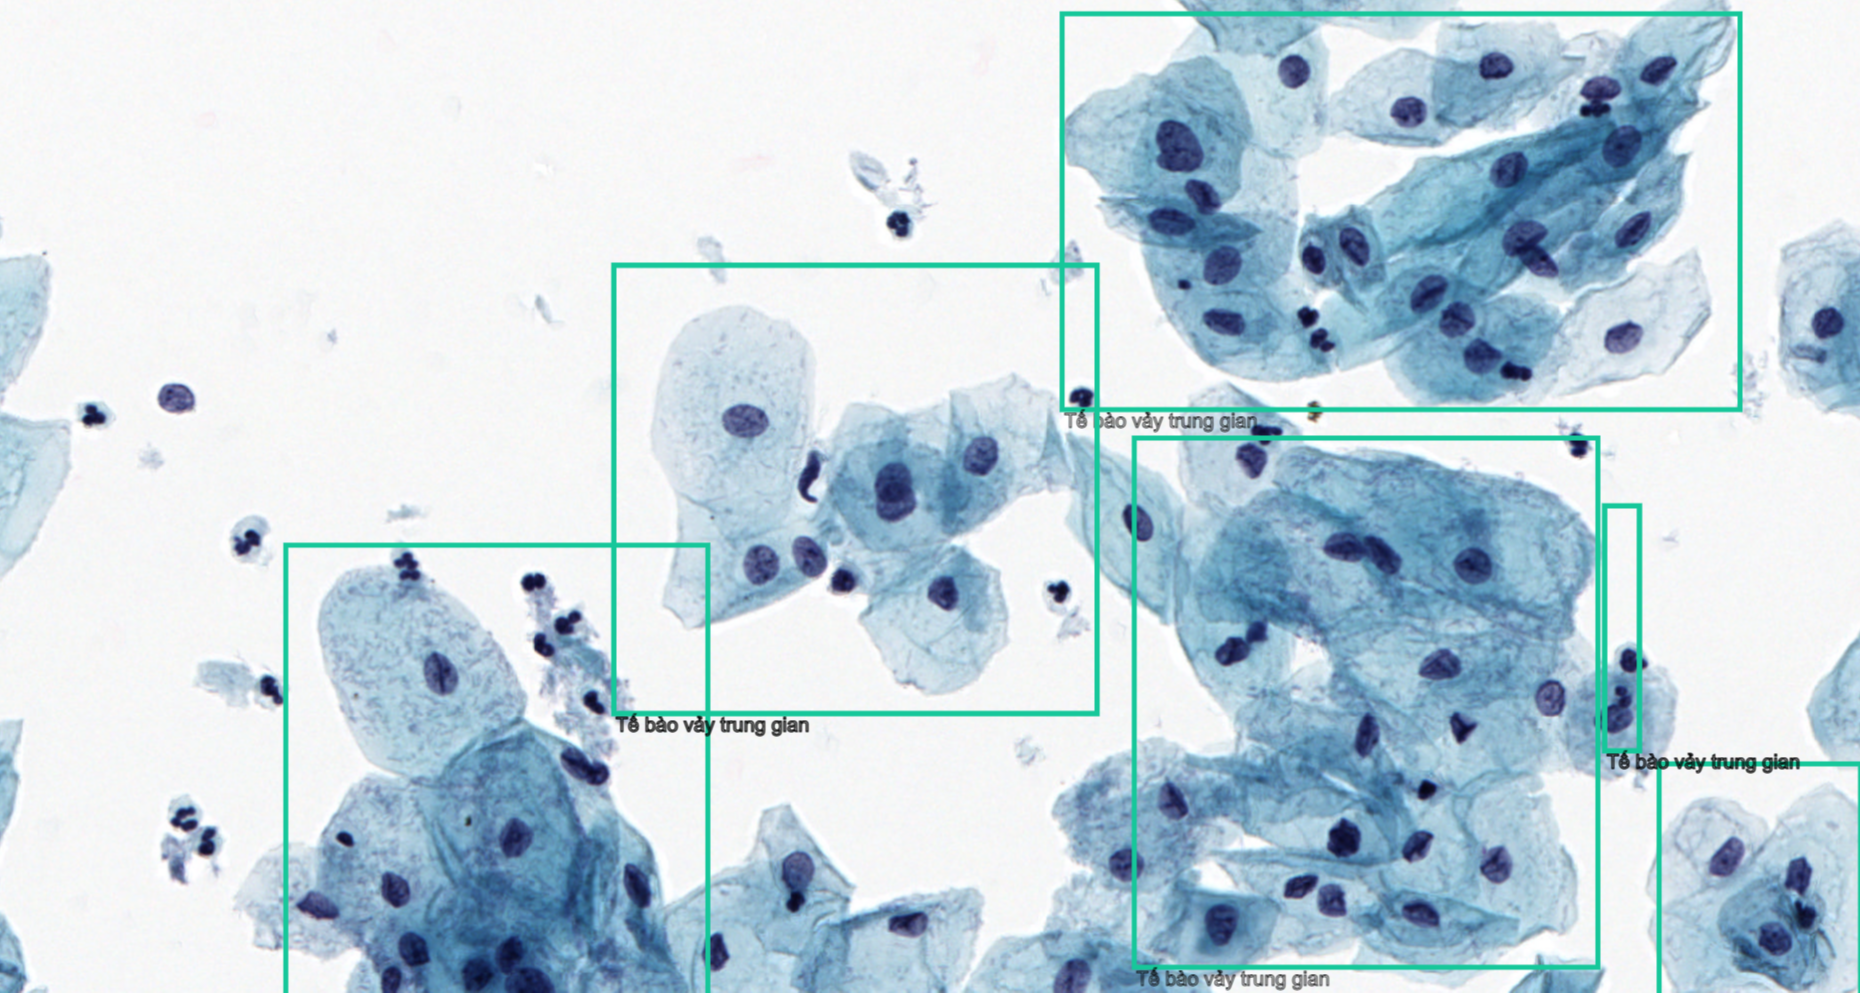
Papanicolaou-stained cervical cytology.
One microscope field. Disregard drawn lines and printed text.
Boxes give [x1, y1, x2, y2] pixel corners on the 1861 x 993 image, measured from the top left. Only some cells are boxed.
1. Neutrophil(s): [44, 342, 144, 458]
2. Neutrophil(s): [124, 784, 240, 898]
3. Neutrophil(s): [203, 495, 288, 594]
4. Intermediate squamous cell(s): [286, 546, 708, 993]
5. Intermediate squamous cell(s): [614, 266, 1098, 714]
6. Neutrophil(s): [872, 187, 925, 250]
7. Intermediate squamous cell(s): [1063, 14, 1741, 410]
8. Intermediate squamous cell(s): [1135, 439, 1598, 968]
9. Intermediate squamous cell(s): [1660, 764, 1861, 993]